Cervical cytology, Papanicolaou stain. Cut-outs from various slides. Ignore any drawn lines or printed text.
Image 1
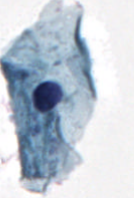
This shows intermediate squamous cell(s).
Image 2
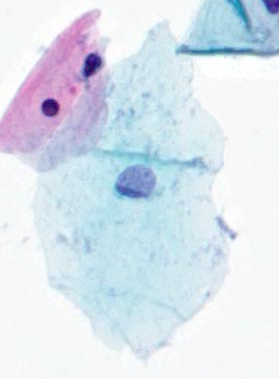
Intermediate squamous cell(s).
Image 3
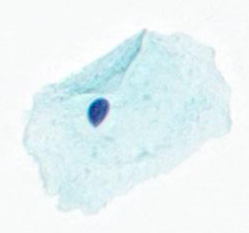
Interpretation: superficial squamous cell(s).
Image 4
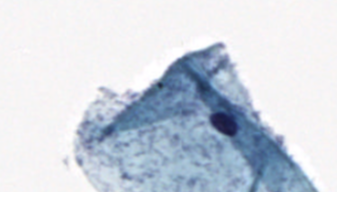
This shows superficial squamous cell(s).